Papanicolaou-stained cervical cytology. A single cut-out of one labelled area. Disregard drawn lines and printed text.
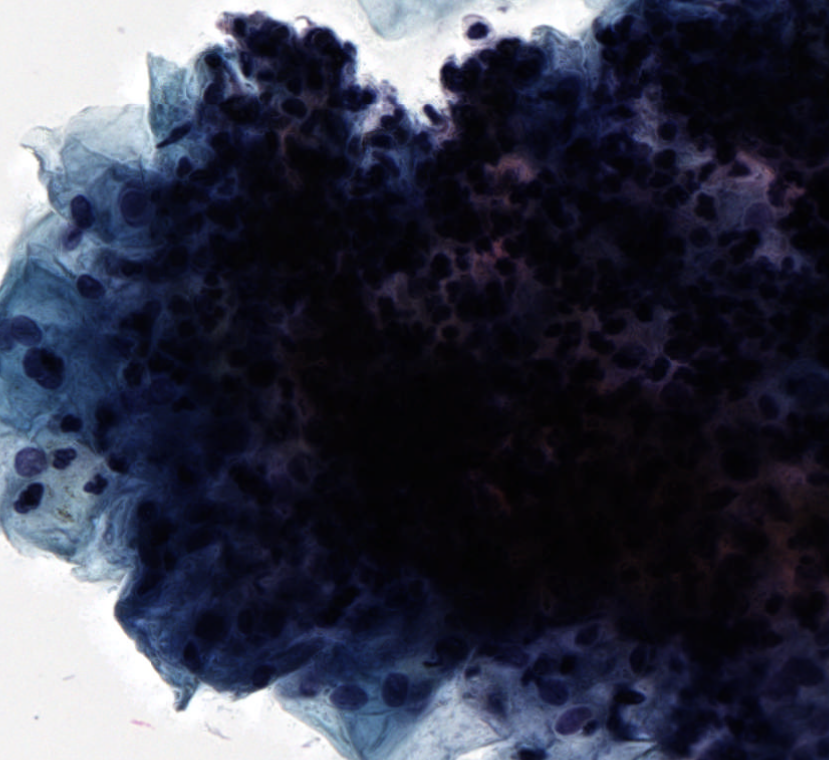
Interpretation: neutrophil(s).